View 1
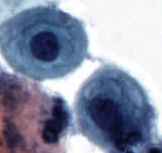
Papanicolaou-stained cervical cytology.
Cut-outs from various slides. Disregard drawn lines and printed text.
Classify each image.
The finding here is parabasal cell(s).
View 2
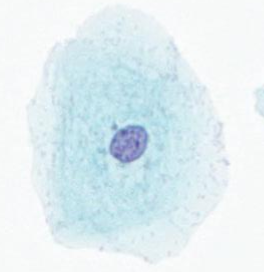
Intermediate squamous cell(s).
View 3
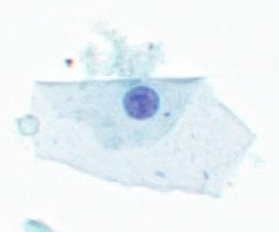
Interpretation: intermediate squamous cell(s).
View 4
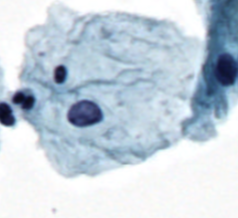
This shows intermediate squamous cell(s).